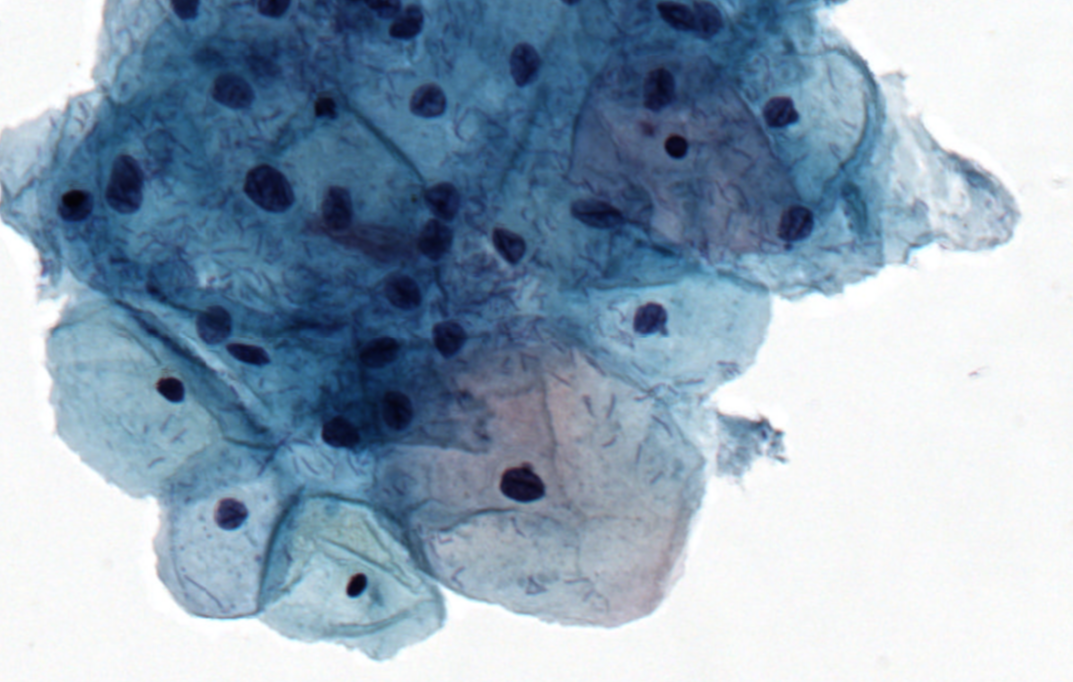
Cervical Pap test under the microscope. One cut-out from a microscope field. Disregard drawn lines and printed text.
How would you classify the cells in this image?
Interpretation: intermediate squamous cell(s).